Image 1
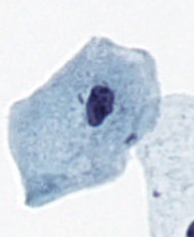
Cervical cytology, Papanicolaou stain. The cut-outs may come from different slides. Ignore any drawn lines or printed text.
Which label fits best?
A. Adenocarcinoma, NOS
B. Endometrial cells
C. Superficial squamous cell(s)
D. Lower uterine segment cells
C. Superficial squamous cell(s)
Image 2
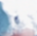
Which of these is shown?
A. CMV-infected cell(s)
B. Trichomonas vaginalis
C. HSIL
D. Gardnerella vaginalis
B. Trichomonas vaginalis
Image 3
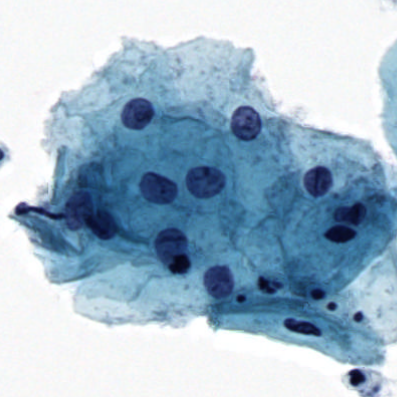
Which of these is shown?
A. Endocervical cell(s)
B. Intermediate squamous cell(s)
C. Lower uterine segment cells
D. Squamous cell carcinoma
B. Intermediate squamous cell(s)